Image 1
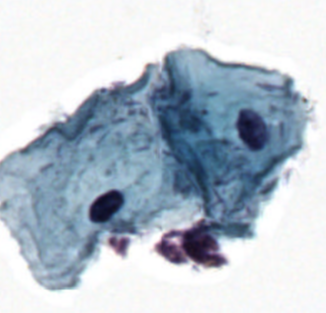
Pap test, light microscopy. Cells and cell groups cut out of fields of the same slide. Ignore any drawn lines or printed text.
Intermediate squamous cell(s). Category: normal cellular component.
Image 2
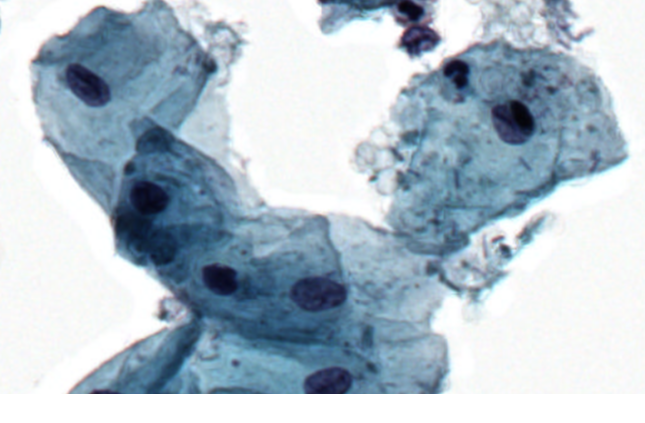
Intermediate squamous cell(s). Category: normal cellular component.
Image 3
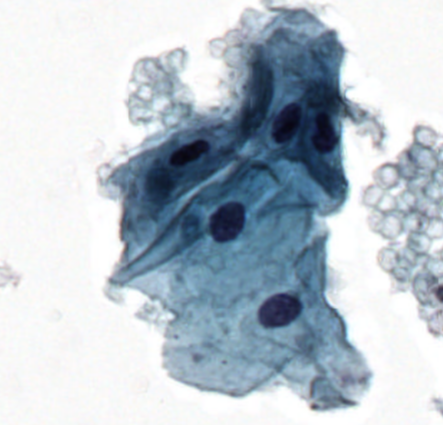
Intermediate squamous cell(s). Category: normal cellular component.
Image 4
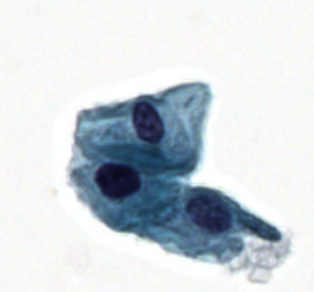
This shows atypical squamous cells of undetermined significance (ASC-US).
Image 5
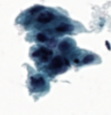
Interpretation: HSIL.
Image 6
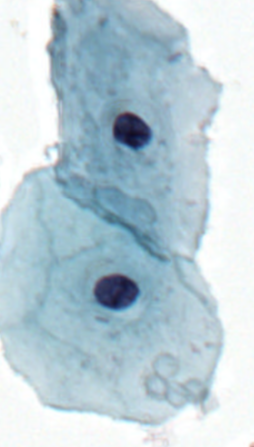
Read as intermediate squamous cell(s).